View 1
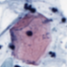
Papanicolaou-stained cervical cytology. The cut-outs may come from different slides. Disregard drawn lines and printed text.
{"finding": "superficial squamous cell(s)", "category": "normal cellular component"}
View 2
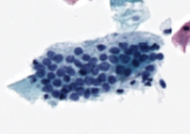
{"finding": "endocervical cell(s)", "category": "normal cellular component"}
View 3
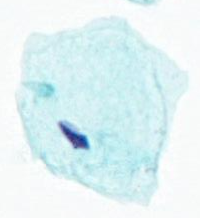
{"finding": "superficial squamous cell(s)", "category": "normal cellular component"}